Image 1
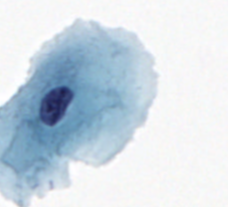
Cervical Pap test under the microscope.
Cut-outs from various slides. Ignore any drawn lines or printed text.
Read as intermediate squamous cell(s).
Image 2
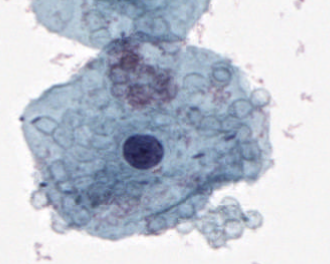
Intermediate squamous cell(s). Category: normal cellular component.
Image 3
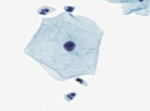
Interpretation: intermediate squamous cell(s).
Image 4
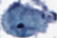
Interpretation: Gardnerella vaginalis.
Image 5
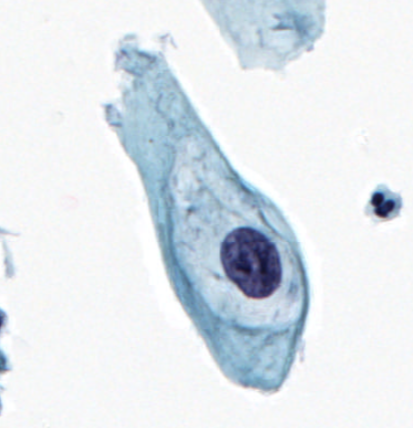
Read as low-grade squamous intraepithelial lesion (LSIL).
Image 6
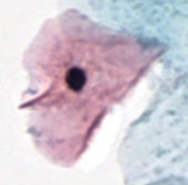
The finding here is superficial squamous cell(s).